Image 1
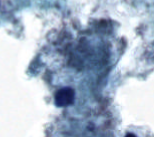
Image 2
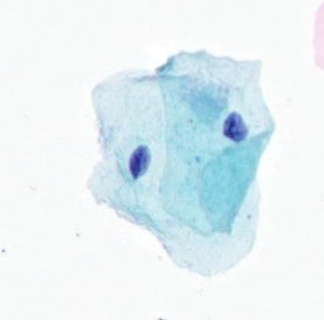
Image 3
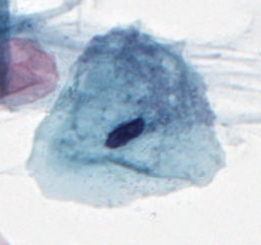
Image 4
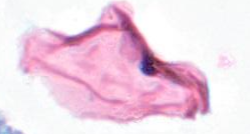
Gynecologic cytology (Pap test).
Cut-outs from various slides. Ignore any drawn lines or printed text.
Image 1: intermediate squamous cell(s)
Image 2: intermediate squamous cell(s)
Image 3: intermediate squamous cell(s)
Image 4: superficial squamous cell(s)